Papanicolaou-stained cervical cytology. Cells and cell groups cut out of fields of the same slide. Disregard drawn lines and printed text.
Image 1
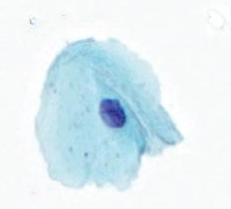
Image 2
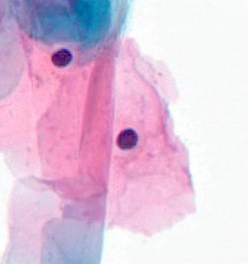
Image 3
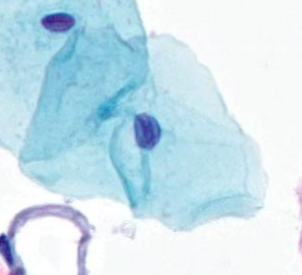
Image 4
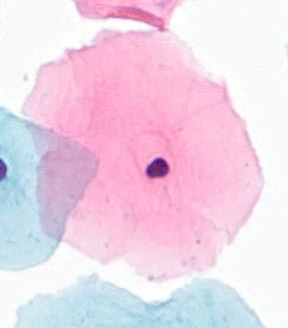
Image 1: intermediate squamous cell(s)
Image 2: superficial squamous cell(s)
Image 3: intermediate squamous cell(s)
Image 4: superficial squamous cell(s)